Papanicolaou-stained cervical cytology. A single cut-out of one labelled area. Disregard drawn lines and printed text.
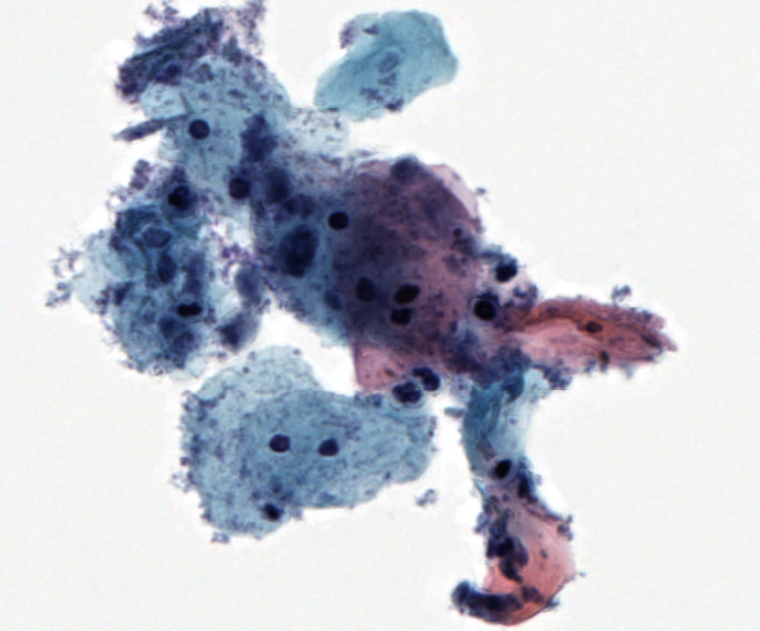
The finding here is shift in flora suggestive of bacterial vaginosis.